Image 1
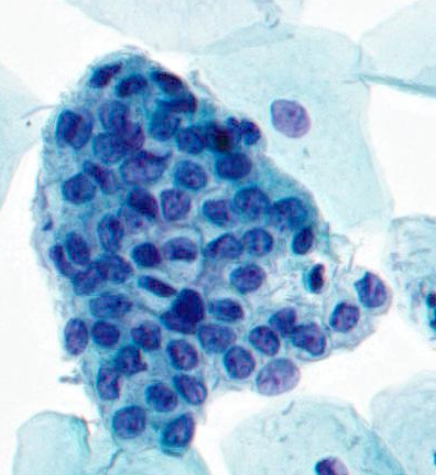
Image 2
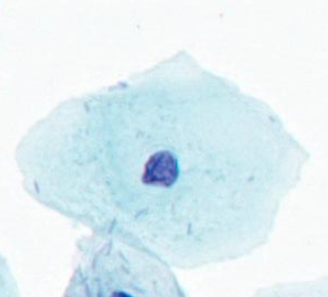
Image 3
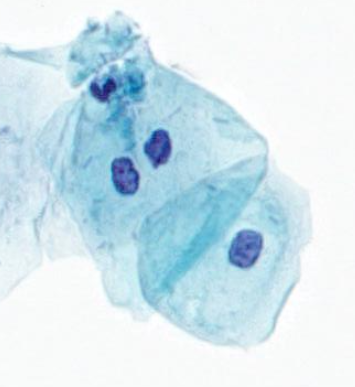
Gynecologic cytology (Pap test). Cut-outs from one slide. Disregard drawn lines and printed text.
Image 1: endocervical glandular cell(s)
Image 2: superficial squamous cell(s)
Image 3: superficial squamous cell(s)